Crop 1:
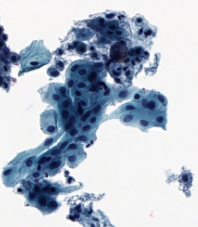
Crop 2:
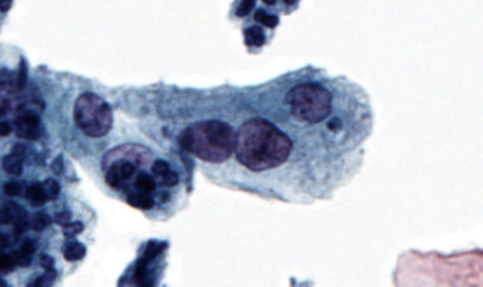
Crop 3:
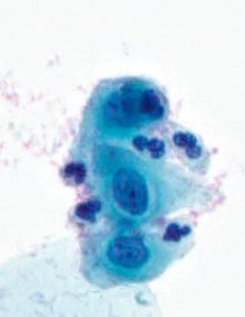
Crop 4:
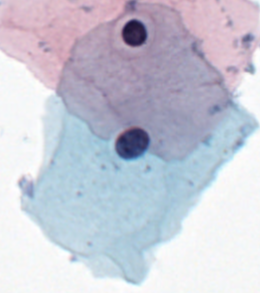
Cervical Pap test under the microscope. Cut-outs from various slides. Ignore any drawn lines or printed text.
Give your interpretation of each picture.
Crop 1: parabasal cell(s)
Crop 2: ASC-H
Crop 3: squamous metaplasia
Crop 4: intermediate squamous cell(s)